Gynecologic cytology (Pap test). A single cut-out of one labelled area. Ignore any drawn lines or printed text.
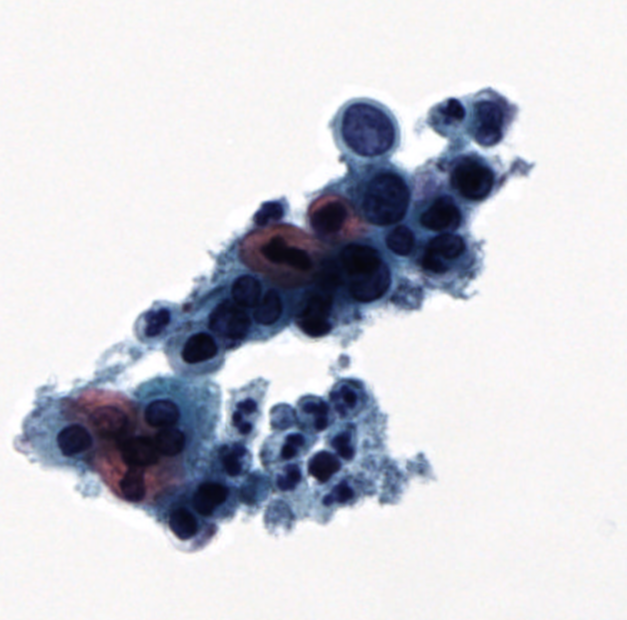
Finding: high-grade squamous intraepithelial lesion (HSIL)
Category: epithelial cell abnormality, squamous